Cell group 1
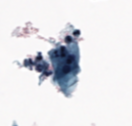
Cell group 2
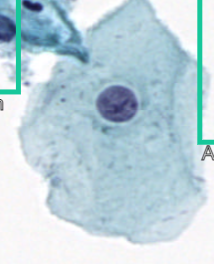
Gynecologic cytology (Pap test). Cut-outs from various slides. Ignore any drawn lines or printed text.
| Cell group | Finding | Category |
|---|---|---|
| 1 | endocervical glandular cell(s) | normal cellular component |
| 2 | intermediate squamous cell(s) | normal cellular component |